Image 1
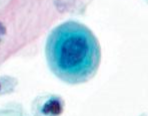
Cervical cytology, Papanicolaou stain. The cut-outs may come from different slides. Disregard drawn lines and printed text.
Squamous metaplasia.
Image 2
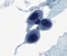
The finding here is HSIL.
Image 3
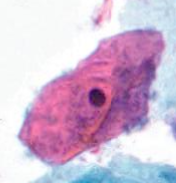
Gardnerella vaginalis.
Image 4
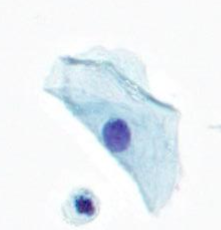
Intermediate squamous cell(s). Category: normal cellular component.
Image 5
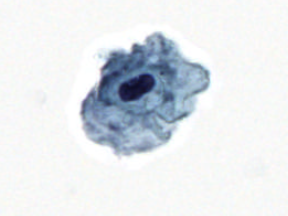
This shows intermediate squamous cell(s).
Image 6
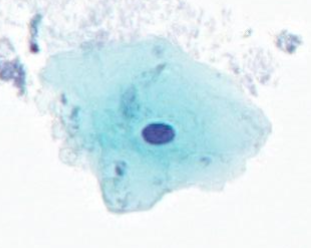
Intermediate squamous cell(s).
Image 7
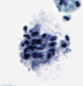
Polymorphonuclear neutrophil(s).
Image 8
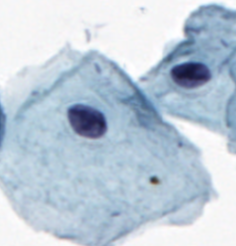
Read as intermediate squamous cell(s).